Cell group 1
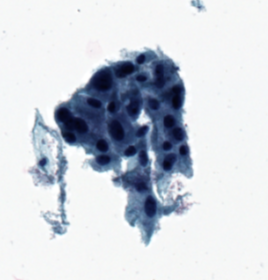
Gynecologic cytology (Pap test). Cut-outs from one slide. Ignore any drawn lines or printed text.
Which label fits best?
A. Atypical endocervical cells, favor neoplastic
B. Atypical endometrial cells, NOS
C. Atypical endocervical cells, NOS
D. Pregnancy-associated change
C. Atypical endocervical cells, NOS
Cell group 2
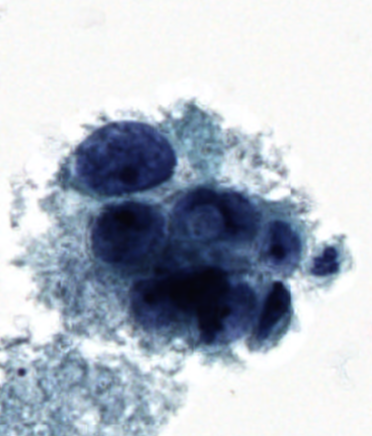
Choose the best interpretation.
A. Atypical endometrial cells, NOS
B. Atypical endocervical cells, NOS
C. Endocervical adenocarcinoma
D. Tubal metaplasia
B. Atypical endocervical cells, NOS
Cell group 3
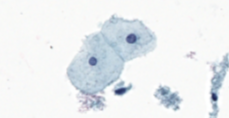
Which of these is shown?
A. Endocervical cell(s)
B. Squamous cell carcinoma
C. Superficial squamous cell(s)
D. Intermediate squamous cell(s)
D. Intermediate squamous cell(s)